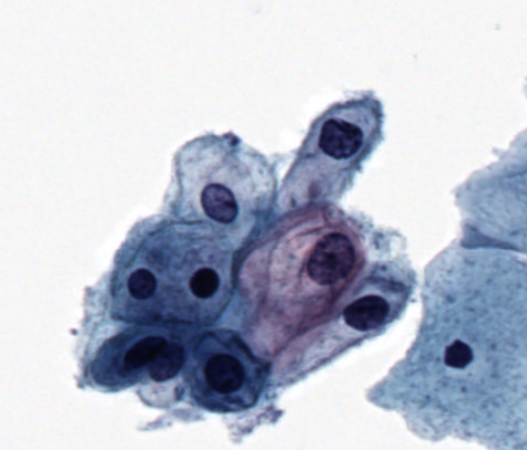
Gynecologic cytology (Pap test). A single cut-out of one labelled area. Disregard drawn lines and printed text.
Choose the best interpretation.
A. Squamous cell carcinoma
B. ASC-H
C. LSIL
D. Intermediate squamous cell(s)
C. LSIL